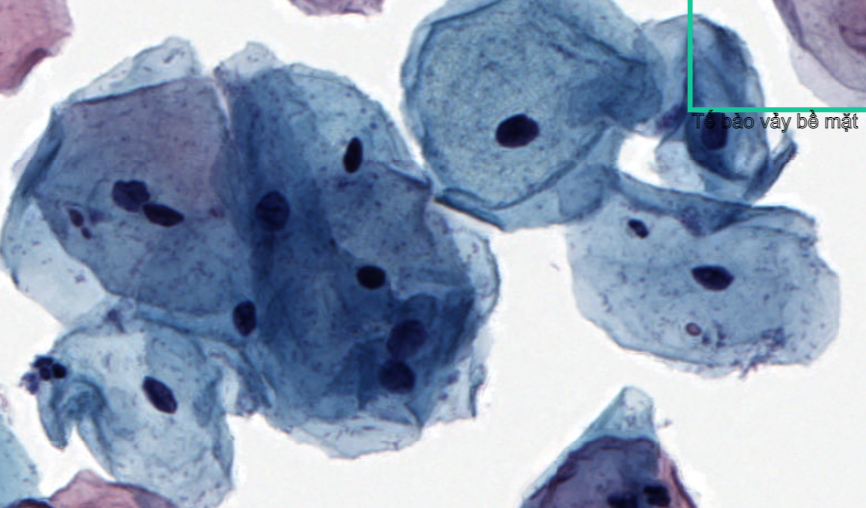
Pap test, light microscopy.
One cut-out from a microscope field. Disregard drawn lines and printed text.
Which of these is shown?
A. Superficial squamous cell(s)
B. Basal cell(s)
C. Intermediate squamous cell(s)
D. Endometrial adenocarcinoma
C. Intermediate squamous cell(s)